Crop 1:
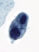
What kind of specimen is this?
Pap test, light microscopy.
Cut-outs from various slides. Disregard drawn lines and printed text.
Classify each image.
Interpretation: atypical squamous cells, cannot exclude HSIL (ASC-H).
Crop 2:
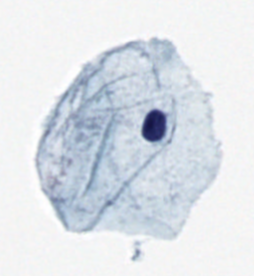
This shows superficial squamous cell(s).
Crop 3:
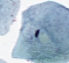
Intermediate squamous cell(s).
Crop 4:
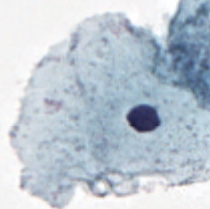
Seen here: intermediate squamous cell(s) (category: normal cellular component).